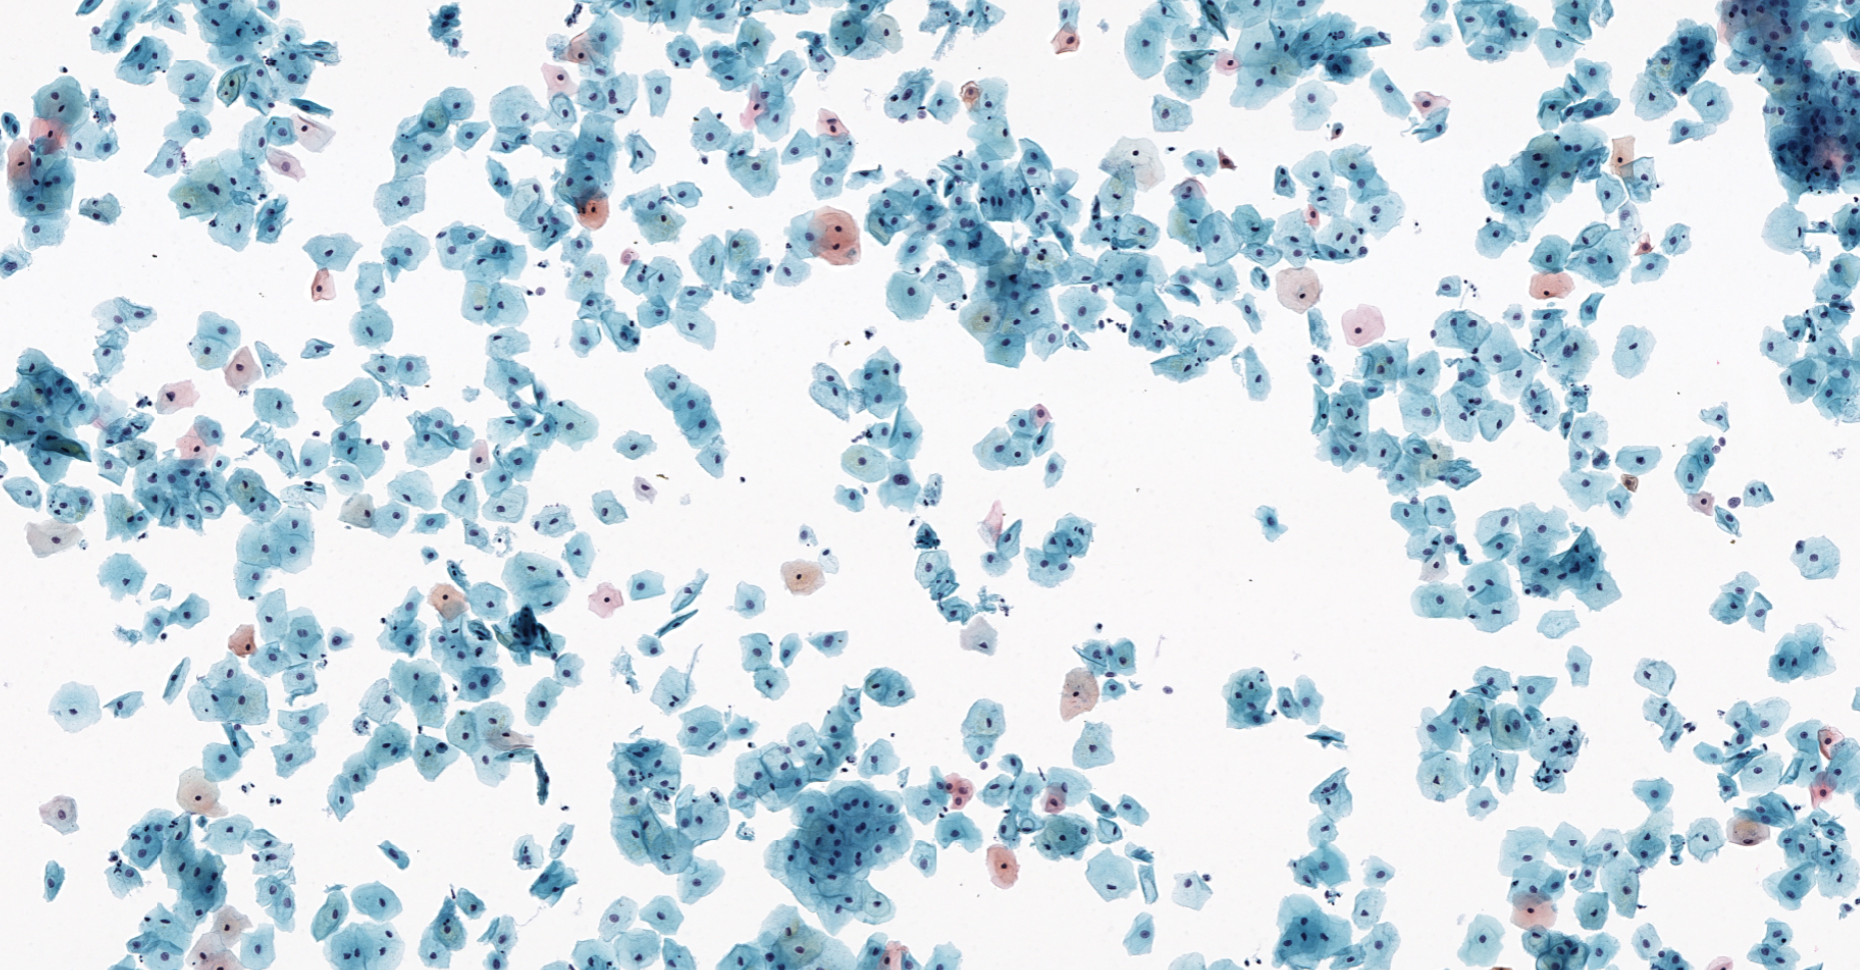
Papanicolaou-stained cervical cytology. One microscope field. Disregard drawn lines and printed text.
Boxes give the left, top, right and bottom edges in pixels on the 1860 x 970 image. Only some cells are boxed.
1. ASC-US: left=859, top=447, right=935, bottom=521